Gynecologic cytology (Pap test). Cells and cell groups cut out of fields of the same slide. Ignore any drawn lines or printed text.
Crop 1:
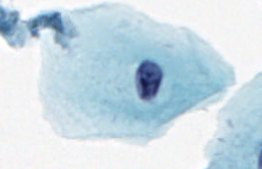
Read as intermediate squamous cell(s).
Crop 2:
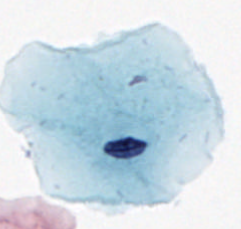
Superficial squamous cell(s). Category: normal cellular component.
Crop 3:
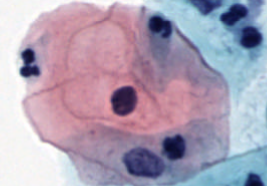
Superficial squamous cell(s). Category: normal cellular component.
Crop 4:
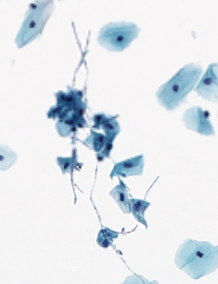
Seen here: fungal organisms morphologically consistent with Candida spp. (category: organism).